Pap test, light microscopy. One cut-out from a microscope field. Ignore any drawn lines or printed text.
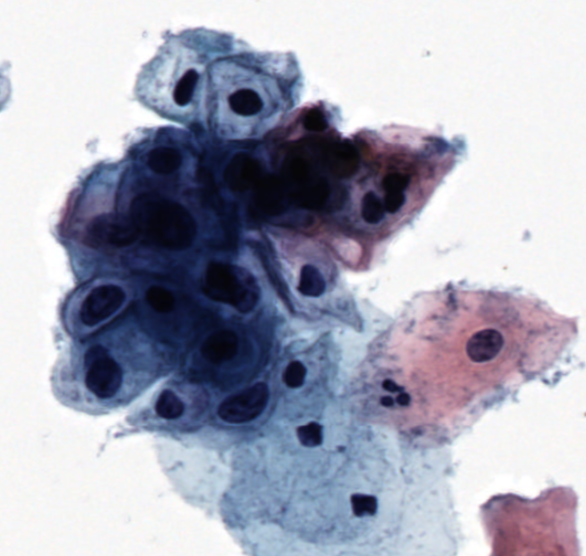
Finding: LSIL
Category: epithelial cell abnormality, squamous